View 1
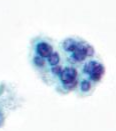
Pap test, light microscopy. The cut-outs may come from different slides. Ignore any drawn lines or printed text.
This shows neutrophil(s).
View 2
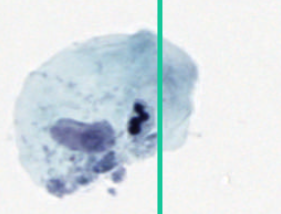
Intermediate squamous cell(s). Category: normal cellular component.
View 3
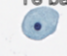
This shows squamous metaplasia.
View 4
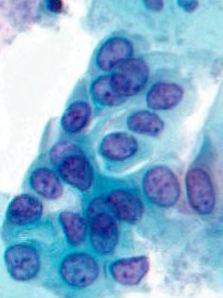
Interpretation: squamous metaplasia.
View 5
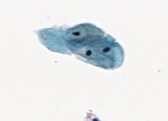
This shows superficial squamous cell(s).
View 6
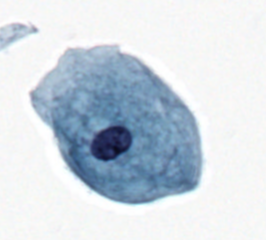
Intermediate squamous cell(s).